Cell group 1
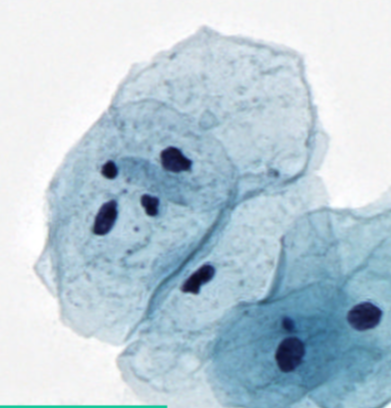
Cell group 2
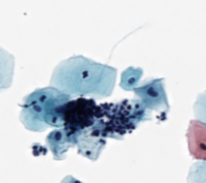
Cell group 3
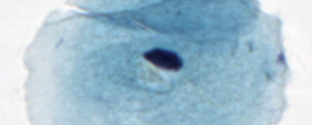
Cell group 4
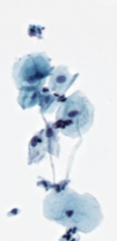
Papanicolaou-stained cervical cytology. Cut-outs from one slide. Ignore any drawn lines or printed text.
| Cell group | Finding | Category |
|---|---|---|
| 1 | superficial squamous cell(s) | normal cellular component |
| 2 | Candida spp. | organism |
| 3 | superficial squamous cell(s) | normal cellular component |
| 4 | Candida spp. | organism |